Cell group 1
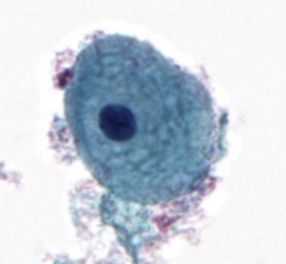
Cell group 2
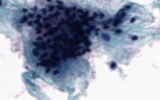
Pap test, light microscopy.
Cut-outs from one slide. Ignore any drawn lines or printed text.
{"cell_group_1": "parabasal cell(s)", "cell_group_2": "endocervical cell(s)"}